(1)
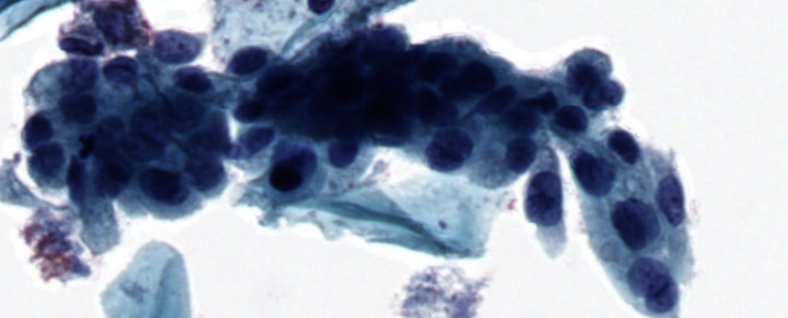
Cervical Pap test under the microscope.
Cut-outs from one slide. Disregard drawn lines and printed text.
Seen here: endocervical glandular cell(s) (category: normal cellular component).
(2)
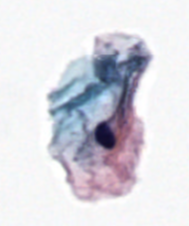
Read as superficial squamous cell(s).
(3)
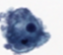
The finding here is Gardnerella vaginalis.
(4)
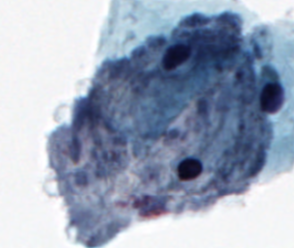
The finding here is Gardnerella vaginalis.
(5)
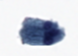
Interpretation: endocervical glandular cell(s).